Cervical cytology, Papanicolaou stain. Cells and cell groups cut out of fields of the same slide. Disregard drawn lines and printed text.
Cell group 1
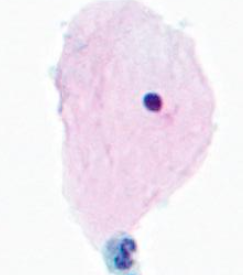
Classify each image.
Read as superficial squamous cell(s).
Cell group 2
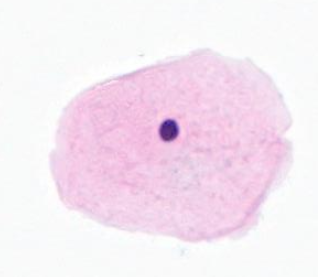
Superficial squamous cell(s). Category: normal cellular component.
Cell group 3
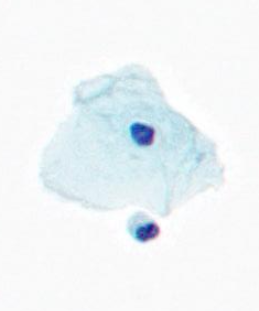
The finding here is intermediate squamous cell(s).
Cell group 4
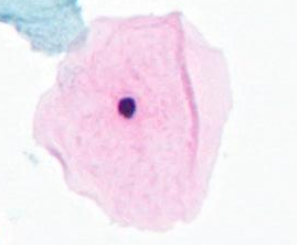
Superficial squamous cell(s).
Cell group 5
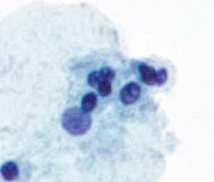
Interpretation: polymorphonuclear neutrophil(s).
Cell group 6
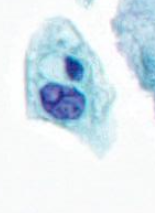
Seen here: LSIL (category: epithelial cell abnormality, squamous).